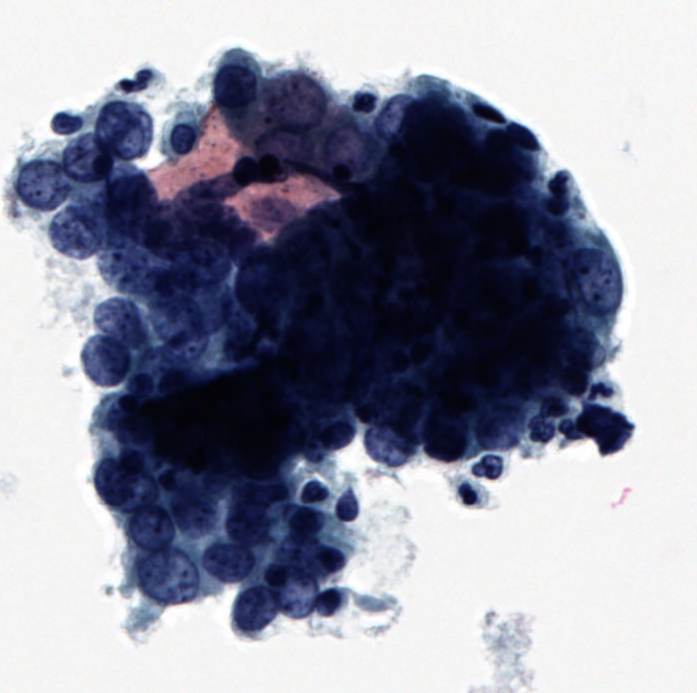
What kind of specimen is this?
Gynecologic cytology (Pap test).
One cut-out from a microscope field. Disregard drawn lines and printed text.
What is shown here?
The finding here is endometrial cells.